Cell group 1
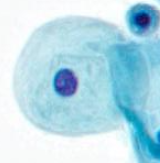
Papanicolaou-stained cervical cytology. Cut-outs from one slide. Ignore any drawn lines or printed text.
{"finding": "intermediate squamous cell(s)", "category": "normal cellular component"}
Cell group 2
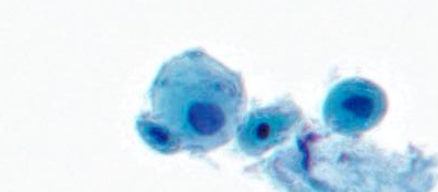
{"finding": "squamous metaplasia", "category": "non-neoplastic finding"}
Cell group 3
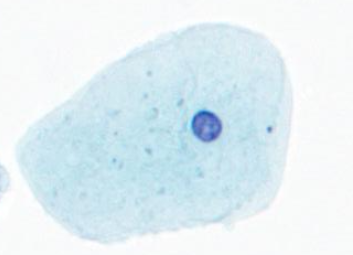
{"finding": "intermediate squamous cell(s)", "category": "normal cellular component"}
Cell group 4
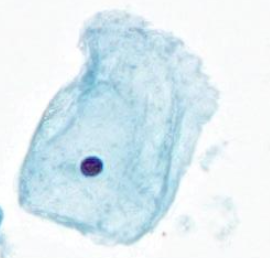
{"finding": "superficial squamous cell(s)", "category": "normal cellular component"}